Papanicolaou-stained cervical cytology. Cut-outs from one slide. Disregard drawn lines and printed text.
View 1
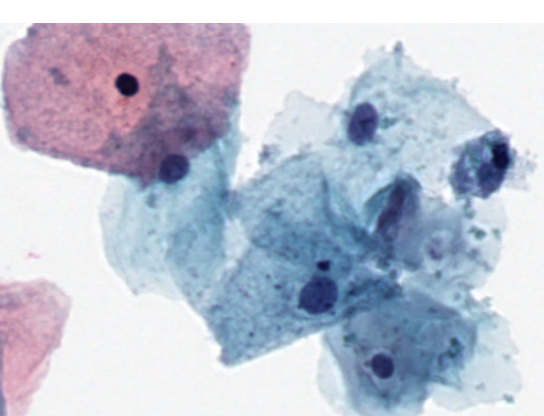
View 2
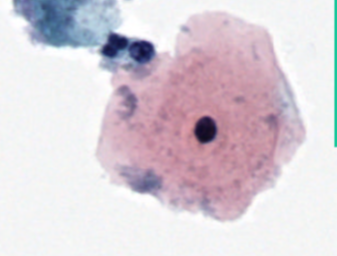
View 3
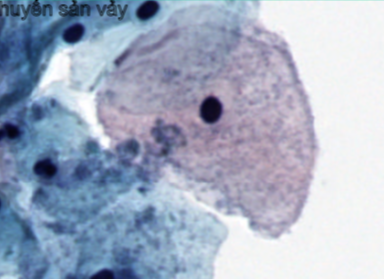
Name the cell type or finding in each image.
View 1: Gardnerella vaginalis
View 2: superficial squamous cell(s)
View 3: Gardnerella vaginalis